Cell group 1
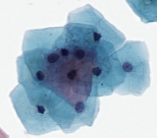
Cervical cytology, Papanicolaou stain.
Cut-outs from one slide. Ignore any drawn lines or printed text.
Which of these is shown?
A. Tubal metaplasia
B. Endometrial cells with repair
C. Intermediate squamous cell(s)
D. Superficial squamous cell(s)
C. Intermediate squamous cell(s)
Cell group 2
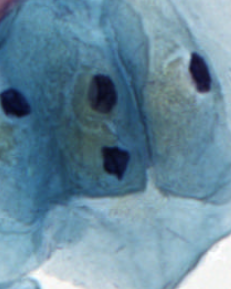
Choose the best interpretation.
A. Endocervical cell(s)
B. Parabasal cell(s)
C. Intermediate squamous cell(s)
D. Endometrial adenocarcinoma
C. Intermediate squamous cell(s)
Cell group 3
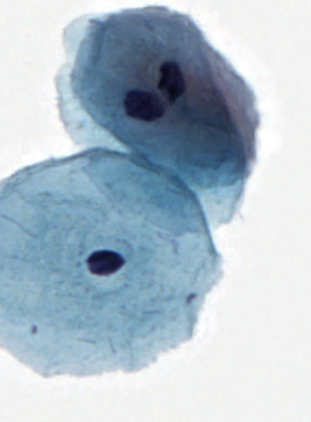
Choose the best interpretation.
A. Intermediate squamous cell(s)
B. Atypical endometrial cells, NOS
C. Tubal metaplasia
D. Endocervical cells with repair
A. Intermediate squamous cell(s)